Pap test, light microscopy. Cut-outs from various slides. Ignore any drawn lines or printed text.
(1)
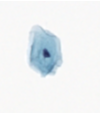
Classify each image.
The finding here is intermediate squamous cell(s).
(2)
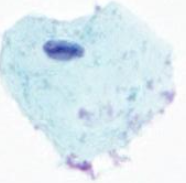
Interpretation: shift in flora suggestive of bacterial vaginosis.
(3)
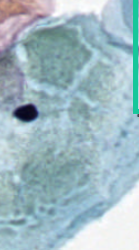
Read as superficial squamous cell(s).
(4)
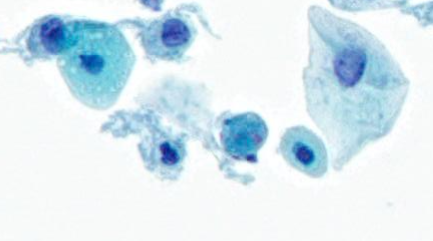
Read as parabasal cell(s).